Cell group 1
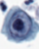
Pap test, light microscopy.
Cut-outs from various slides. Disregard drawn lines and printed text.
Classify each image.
Read as low-grade squamous intraepithelial lesion (LSIL).
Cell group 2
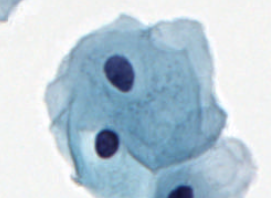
Intermediate squamous cell(s).
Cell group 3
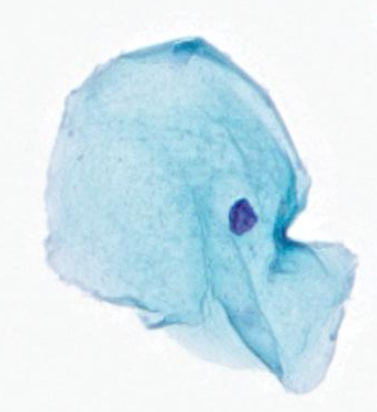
Seen here: superficial squamous cell(s) (category: normal cellular component).
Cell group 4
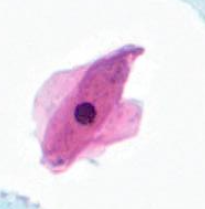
Superficial squamous cell(s). Category: normal cellular component.
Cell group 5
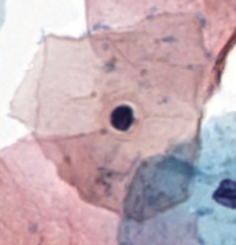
The finding here is superficial squamous cell(s).
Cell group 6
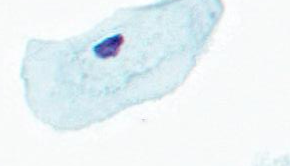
Superficial squamous cell(s). Category: normal cellular component.
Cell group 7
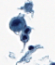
Interpretation: parabasal cell(s).
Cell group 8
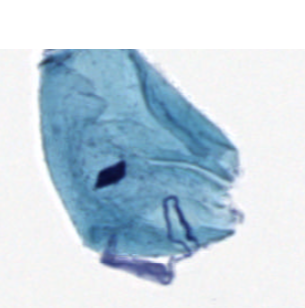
Read as superficial squamous cell(s).